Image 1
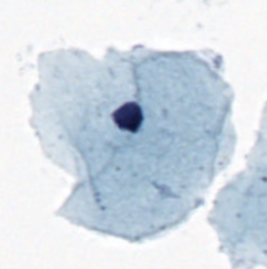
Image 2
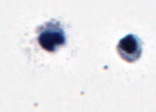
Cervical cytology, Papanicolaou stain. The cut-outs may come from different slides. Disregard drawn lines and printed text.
Image 1: superficial squamous cell(s)
Image 2: polymorphonuclear neutrophil(s)